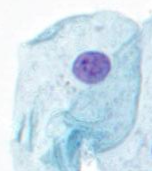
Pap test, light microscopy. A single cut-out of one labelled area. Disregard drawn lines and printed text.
The finding here is intermediate squamous cell(s).